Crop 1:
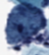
Papanicolaou-stained cervical cytology.
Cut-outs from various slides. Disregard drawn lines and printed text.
Shift in flora suggestive of bacterial vaginosis. Category: organism.
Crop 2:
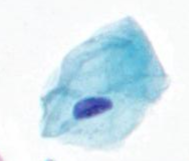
Read as intermediate squamous cell(s).
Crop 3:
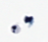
Polymorphonuclear neutrophil(s).
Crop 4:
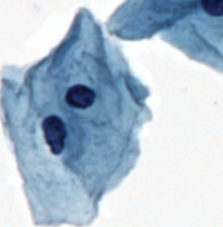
Intermediate squamous cell(s).